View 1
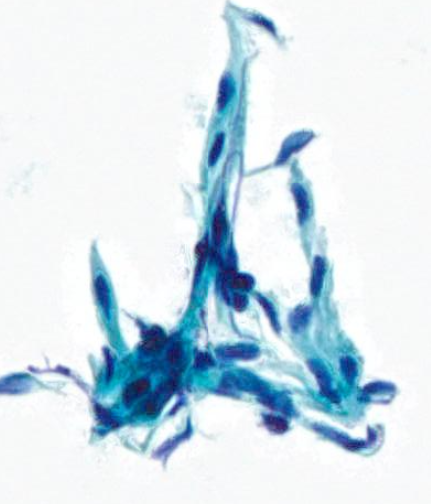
Gynecologic cytology (Pap test).
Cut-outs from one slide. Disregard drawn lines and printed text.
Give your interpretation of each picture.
Squamous metaplasia. Category: non-neoplastic finding.
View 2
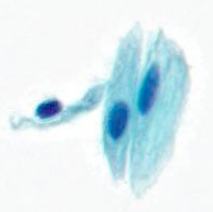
Read as squamous metaplasia.
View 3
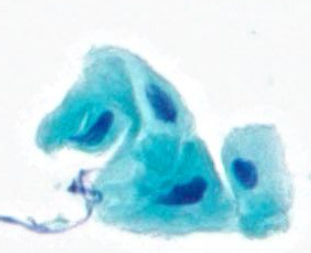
Interpretation: squamous metaplasia.
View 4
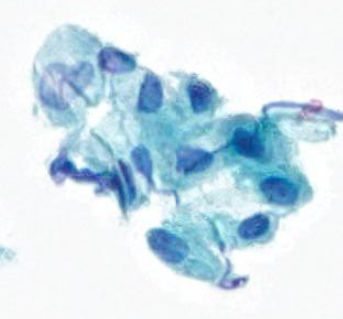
Squamous metaplasia. Category: non-neoplastic finding.
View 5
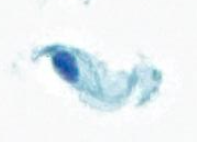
Squamous metaplasia. Category: non-neoplastic finding.